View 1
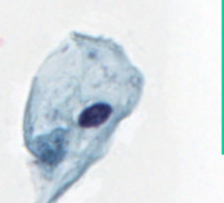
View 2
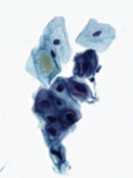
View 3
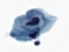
Cervical cytology, Papanicolaou stain.
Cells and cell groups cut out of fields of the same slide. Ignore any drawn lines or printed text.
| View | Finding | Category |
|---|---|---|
| 1 | intermediate squamous cell(s) | normal cellular component |
| 2 | LSIL | epithelial cell abnormality, squamous |
| 3 | atypical squamous cells of undetermined significance (ASC-US) | epithelial cell abnormality, squamous |